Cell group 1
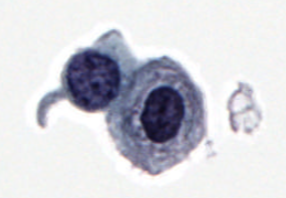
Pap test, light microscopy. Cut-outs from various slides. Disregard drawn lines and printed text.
Finding: high-grade squamous intraepithelial lesion (HSIL)
Category: epithelial cell abnormality, squamous
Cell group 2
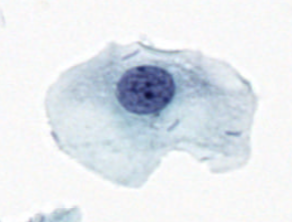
Finding: atypical squamous cells of undetermined significance (ASC-US)
Category: epithelial cell abnormality, squamous
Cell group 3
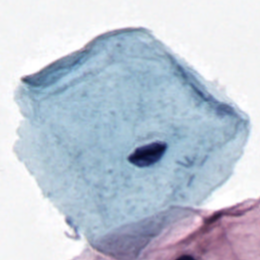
Finding: intermediate squamous cell(s)
Category: normal cellular component